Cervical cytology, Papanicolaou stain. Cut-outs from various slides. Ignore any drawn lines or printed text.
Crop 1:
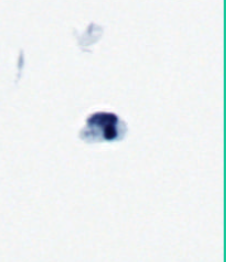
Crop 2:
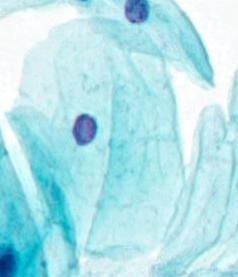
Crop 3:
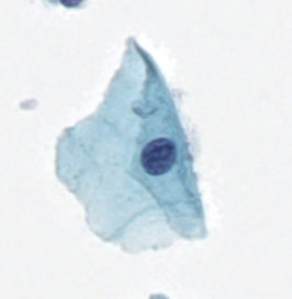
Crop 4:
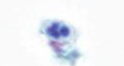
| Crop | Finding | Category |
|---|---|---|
| 1 | polymorphonuclear neutrophil(s) | - |
| 2 | intermediate squamous cell(s) | normal cellular component |
| 3 | intermediate squamous cell(s) | normal cellular component |
| 4 | polymorphonuclear neutrophil(s) | - |